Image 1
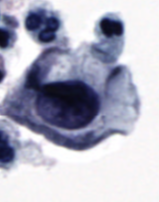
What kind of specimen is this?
Pap test, light microscopy.
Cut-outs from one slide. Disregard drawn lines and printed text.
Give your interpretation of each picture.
LSIL.
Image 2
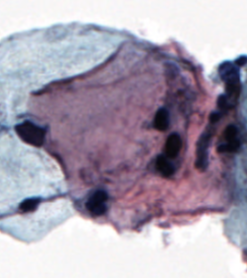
The finding here is superficial squamous cell(s).
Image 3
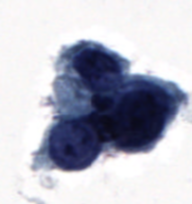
Read as HSIL.
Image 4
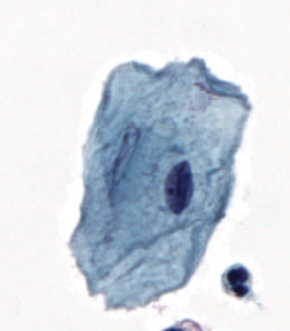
Interpretation: intermediate squamous cell(s).
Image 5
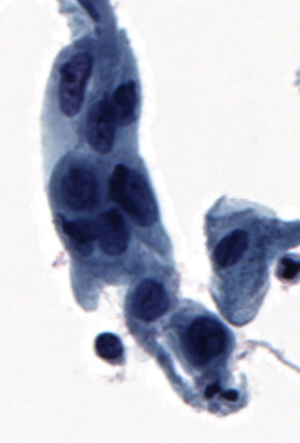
Read as HSIL.
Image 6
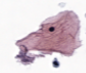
Seen here: superficial squamous cell(s) (category: normal cellular component).
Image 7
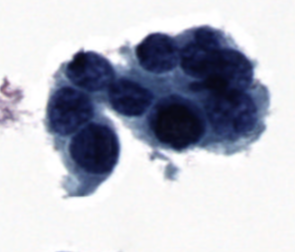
The finding here is HSIL.
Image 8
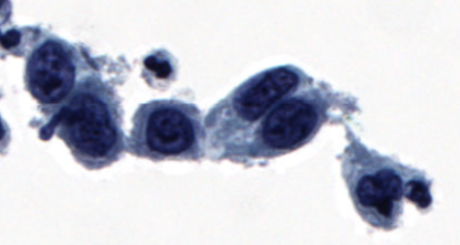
HSIL. Category: epithelial cell abnormality, squamous.